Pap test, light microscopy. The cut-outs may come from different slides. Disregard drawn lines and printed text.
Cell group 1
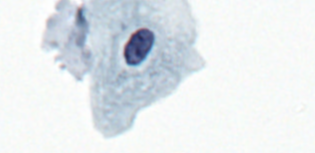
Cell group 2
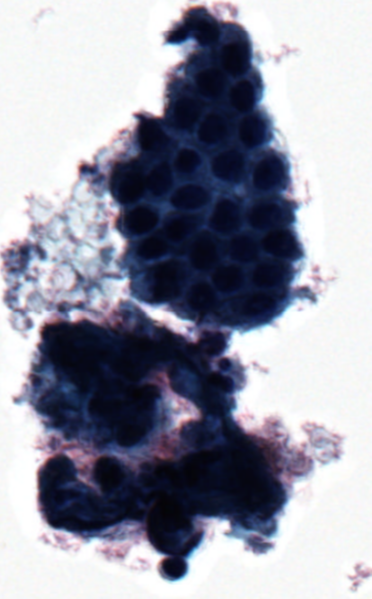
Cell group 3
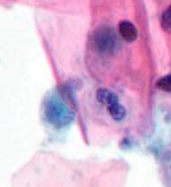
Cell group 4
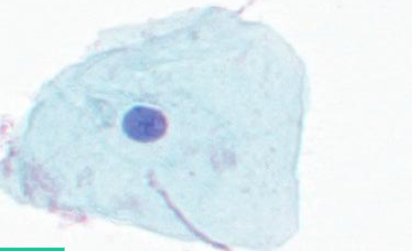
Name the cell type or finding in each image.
Cell group 1: intermediate squamous cell(s)
Cell group 2: endocervical cell(s)
Cell group 3: Trichomonas vaginalis
Cell group 4: intermediate squamous cell(s)